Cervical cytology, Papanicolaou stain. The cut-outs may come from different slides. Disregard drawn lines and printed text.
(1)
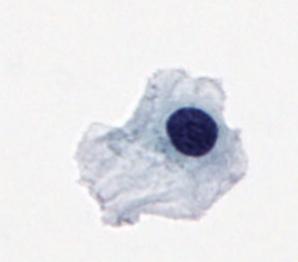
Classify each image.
Intermediate squamous cell(s).
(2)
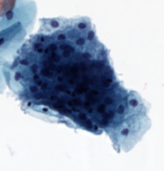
Atypical squamous cells of undetermined significance (ASC-US). Category: epithelial cell abnormality, squamous.